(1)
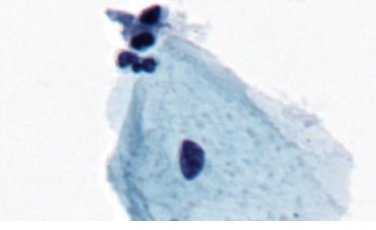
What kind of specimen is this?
Pap test, light microscopy.
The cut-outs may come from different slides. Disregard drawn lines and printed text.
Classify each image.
Superficial squamous cell(s).
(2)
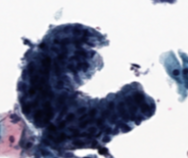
Endocervical glandular cell(s).
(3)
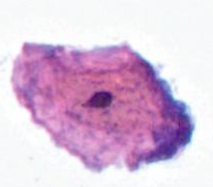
Superficial squamous cell(s). Category: normal cellular component.
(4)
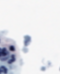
This shows Trichomonas vaginalis.